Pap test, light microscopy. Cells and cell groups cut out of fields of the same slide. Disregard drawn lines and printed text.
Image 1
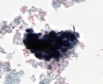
Finding: HSIL
Category: epithelial cell abnormality, squamous
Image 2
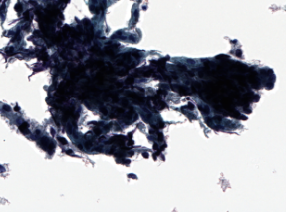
Finding: HSIL
Category: epithelial cell abnormality, squamous